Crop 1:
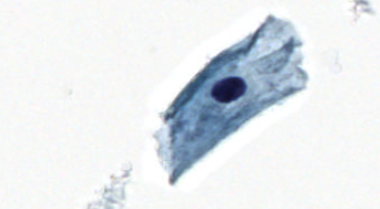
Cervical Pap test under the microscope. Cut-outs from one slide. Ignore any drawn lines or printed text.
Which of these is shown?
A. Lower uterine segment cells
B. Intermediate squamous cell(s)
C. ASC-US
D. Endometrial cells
B. Intermediate squamous cell(s)
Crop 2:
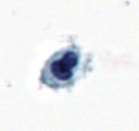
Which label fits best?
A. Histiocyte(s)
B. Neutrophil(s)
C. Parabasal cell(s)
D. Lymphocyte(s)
B. Neutrophil(s)
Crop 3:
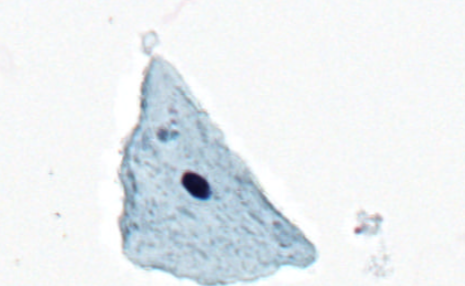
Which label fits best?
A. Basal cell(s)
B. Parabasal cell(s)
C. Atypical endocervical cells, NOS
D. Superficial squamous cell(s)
D. Superficial squamous cell(s)